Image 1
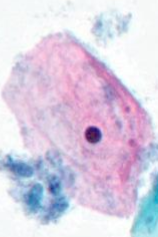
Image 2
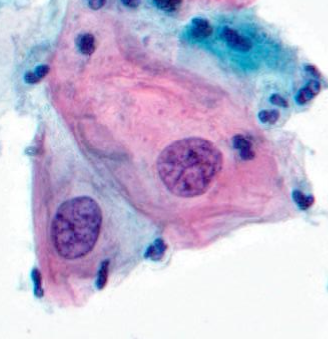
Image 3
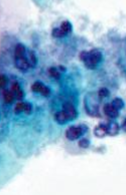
Papanicolaou-stained cervical cytology.
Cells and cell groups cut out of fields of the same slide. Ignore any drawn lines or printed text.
Image 1: superficial squamous cell(s)
Image 2: low-grade squamous intraepithelial lesion (LSIL)
Image 3: polymorphonuclear neutrophil(s)